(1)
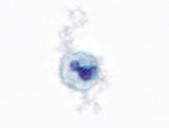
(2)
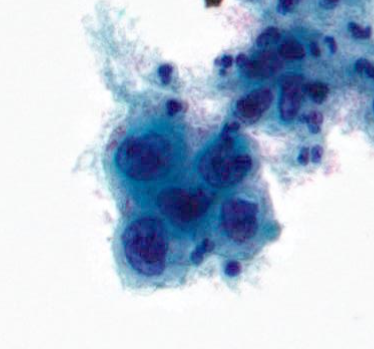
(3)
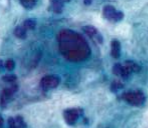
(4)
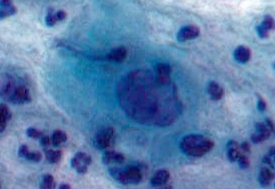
Cervical Pap test under the microscope.
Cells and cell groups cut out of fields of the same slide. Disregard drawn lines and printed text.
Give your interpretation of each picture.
Image 1: polymorphonuclear neutrophil(s)
Image 2: squamous cell carcinoma
Image 3: squamous cell carcinoma
Image 4: LSIL